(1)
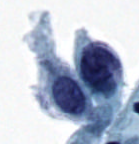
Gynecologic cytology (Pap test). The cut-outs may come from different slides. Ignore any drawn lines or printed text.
This shows high-grade squamous intraepithelial lesion (HSIL).
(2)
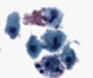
Squamous metaplasia.
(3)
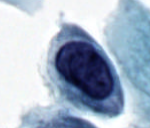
Seen here: high-grade squamous intraepithelial lesion (HSIL) (category: epithelial cell abnormality, squamous).
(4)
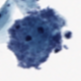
Seen here: shift in flora suggestive of bacterial vaginosis (category: organism).
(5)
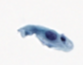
Interpretation: low-grade squamous intraepithelial lesion (LSIL).